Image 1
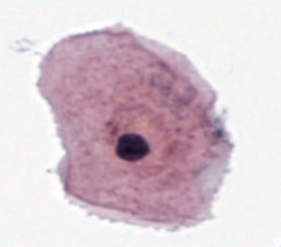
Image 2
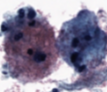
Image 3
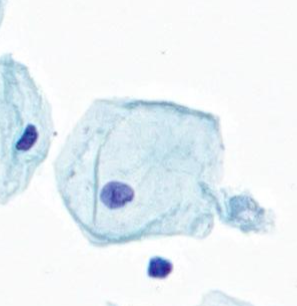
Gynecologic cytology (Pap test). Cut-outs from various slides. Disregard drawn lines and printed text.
Image 1: superficial squamous cell(s)
Image 2: Gardnerella vaginalis (shift in flora suggestive of bacterial vaginosis)
Image 3: intermediate squamous cell(s)